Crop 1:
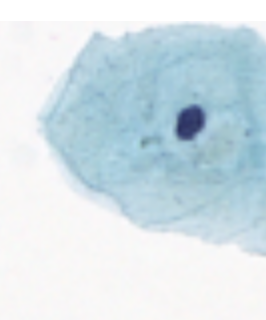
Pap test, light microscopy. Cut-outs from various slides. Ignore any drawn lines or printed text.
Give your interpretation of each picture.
Interpretation: intermediate squamous cell(s).
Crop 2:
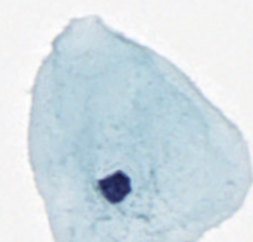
Intermediate squamous cell(s). Category: normal cellular component.
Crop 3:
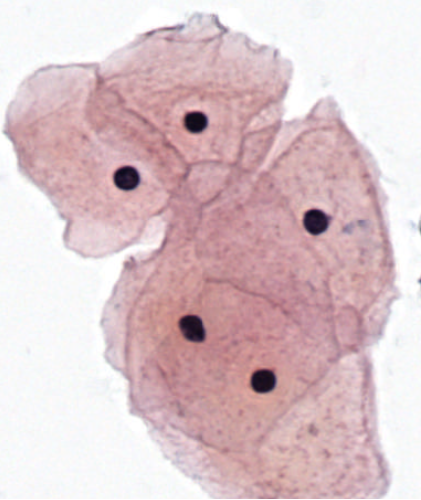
Read as superficial squamous cell(s).
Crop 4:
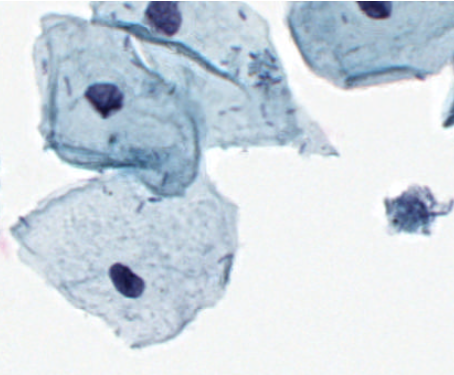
Interpretation: intermediate squamous cell(s).